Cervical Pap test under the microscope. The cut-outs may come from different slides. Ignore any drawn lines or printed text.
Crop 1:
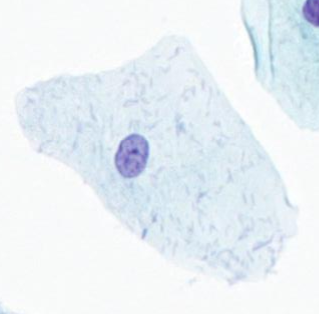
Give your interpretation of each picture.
This shows atypical squamous cells of undetermined significance (ASC-US).
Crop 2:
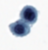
Read as HSIL.
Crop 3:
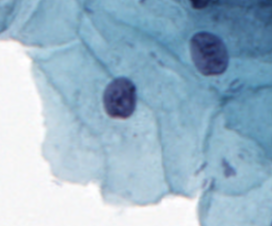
Seen here: intermediate squamous cell(s) (category: normal cellular component).
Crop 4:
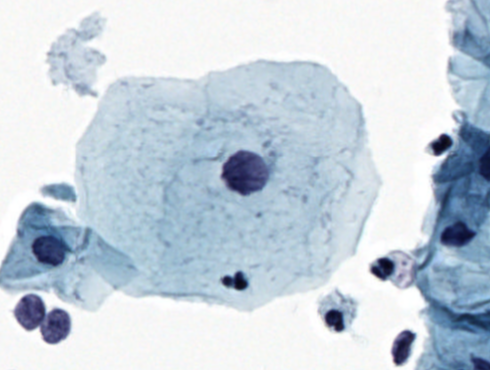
Intermediate squamous cell(s).
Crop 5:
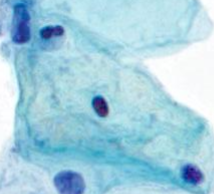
Interpretation: superficial squamous cell(s).